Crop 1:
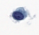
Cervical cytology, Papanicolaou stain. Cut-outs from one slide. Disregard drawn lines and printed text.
Finding: ASC-H
Category: epithelial cell abnormality, squamous
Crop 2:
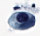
Finding: low-grade squamous intraepithelial lesion (LSIL)
Category: epithelial cell abnormality, squamous